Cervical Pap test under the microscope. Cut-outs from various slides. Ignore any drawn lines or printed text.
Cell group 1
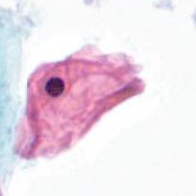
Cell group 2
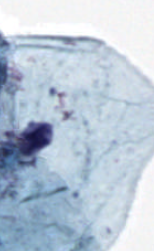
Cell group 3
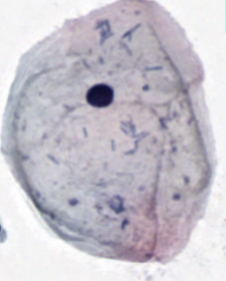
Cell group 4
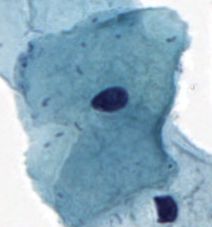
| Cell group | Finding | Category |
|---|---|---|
| 1 | superficial squamous cell(s) | normal cellular component |
| 2 | intermediate squamous cell(s) | normal cellular component |
| 3 | superficial squamous cell(s) | normal cellular component |
| 4 | superficial squamous cell(s) | normal cellular component |